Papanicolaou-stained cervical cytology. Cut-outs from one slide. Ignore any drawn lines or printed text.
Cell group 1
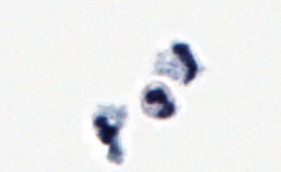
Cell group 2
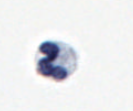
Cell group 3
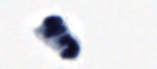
Cell group 1: polymorphonuclear neutrophil(s)
Cell group 2: polymorphonuclear neutrophil(s)
Cell group 3: polymorphonuclear neutrophil(s)